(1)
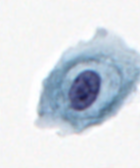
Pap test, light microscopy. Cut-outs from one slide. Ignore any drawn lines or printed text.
ASC-US. Category: epithelial cell abnormality, squamous.
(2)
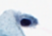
Read as atypical squamous cells, cannot exclude HSIL (ASC-H).
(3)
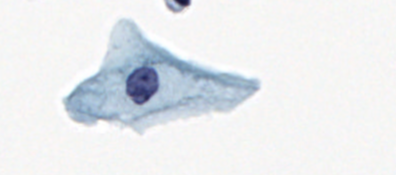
Seen here: intermediate squamous cell(s) (category: normal cellular component).